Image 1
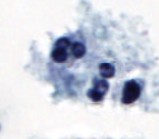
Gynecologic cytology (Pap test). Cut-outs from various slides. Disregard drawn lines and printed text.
The finding here is polymorphonuclear neutrophil(s).
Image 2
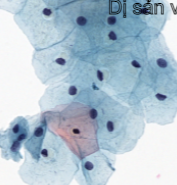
Intermediate squamous cell(s). Category: normal cellular component.
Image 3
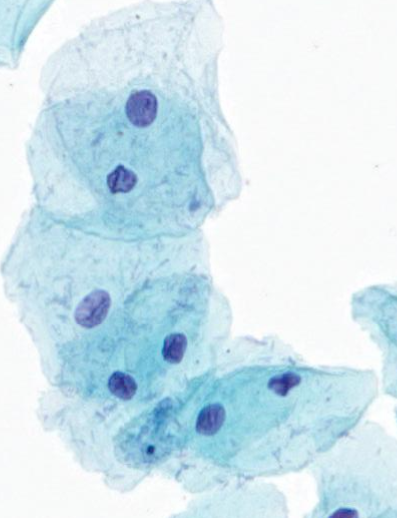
The finding here is intermediate squamous cell(s).
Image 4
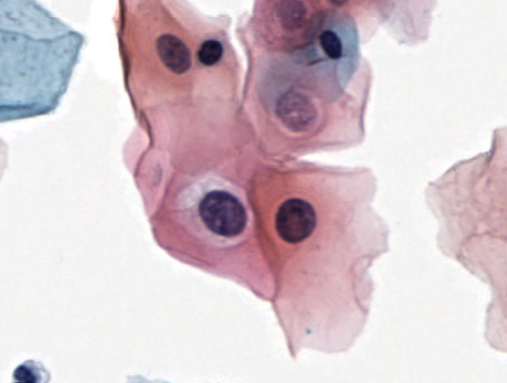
Read as ASC-US.
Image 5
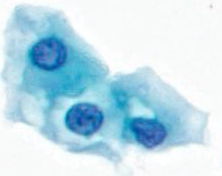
Intermediate squamous cell(s).